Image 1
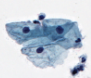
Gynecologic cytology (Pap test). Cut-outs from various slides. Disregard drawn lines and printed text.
This shows intermediate squamous cell(s).
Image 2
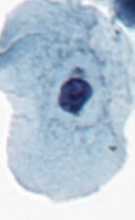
Intermediate squamous cell(s). Category: normal cellular component.
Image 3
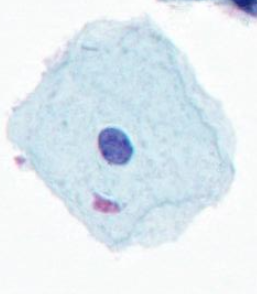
Interpretation: intermediate squamous cell(s).
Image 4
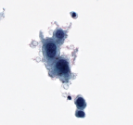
Interpretation: high-grade squamous intraepithelial lesion (HSIL).
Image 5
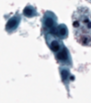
Seen here: squamous metaplasia (category: non-neoplastic finding).